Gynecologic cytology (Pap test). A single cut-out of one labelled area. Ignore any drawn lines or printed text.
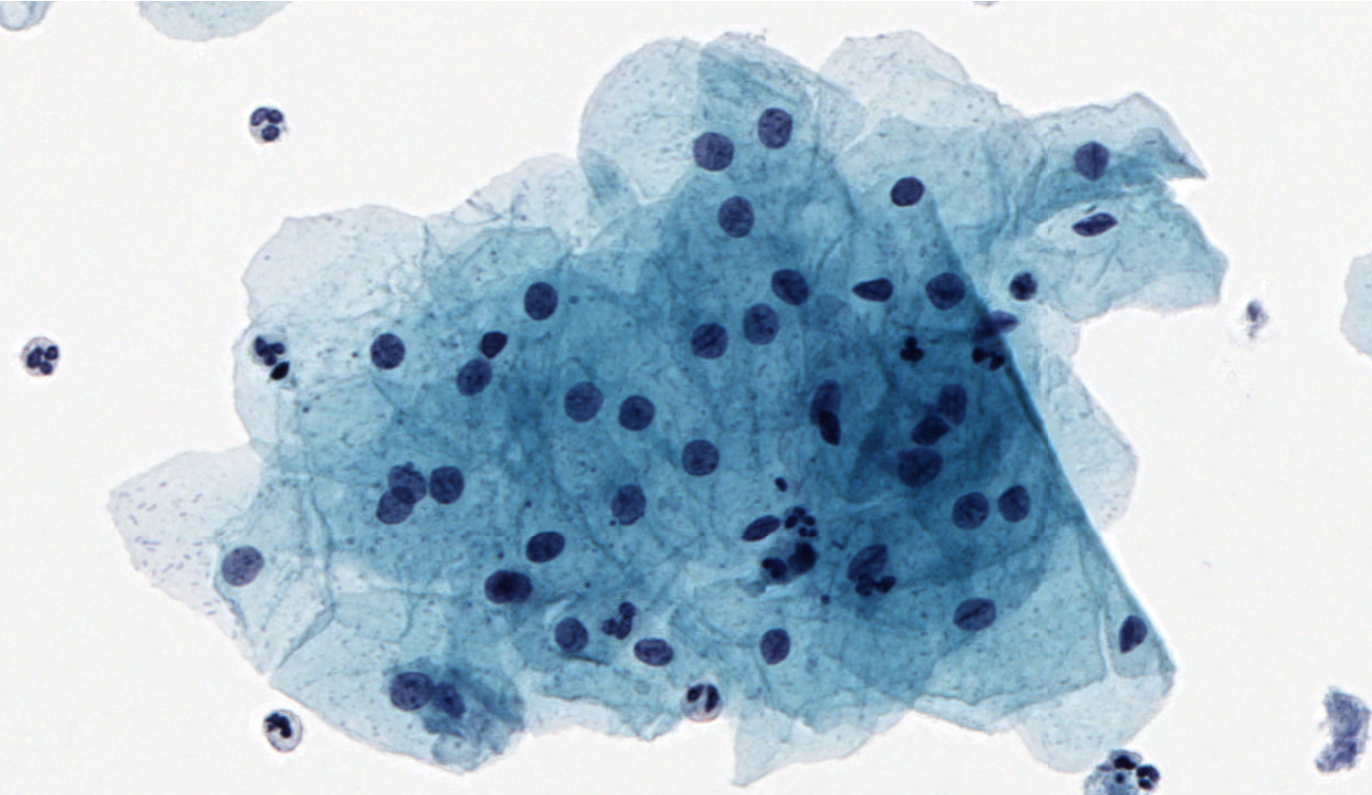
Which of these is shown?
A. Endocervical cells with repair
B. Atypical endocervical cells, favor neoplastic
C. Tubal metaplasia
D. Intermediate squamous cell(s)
D. Intermediate squamous cell(s)